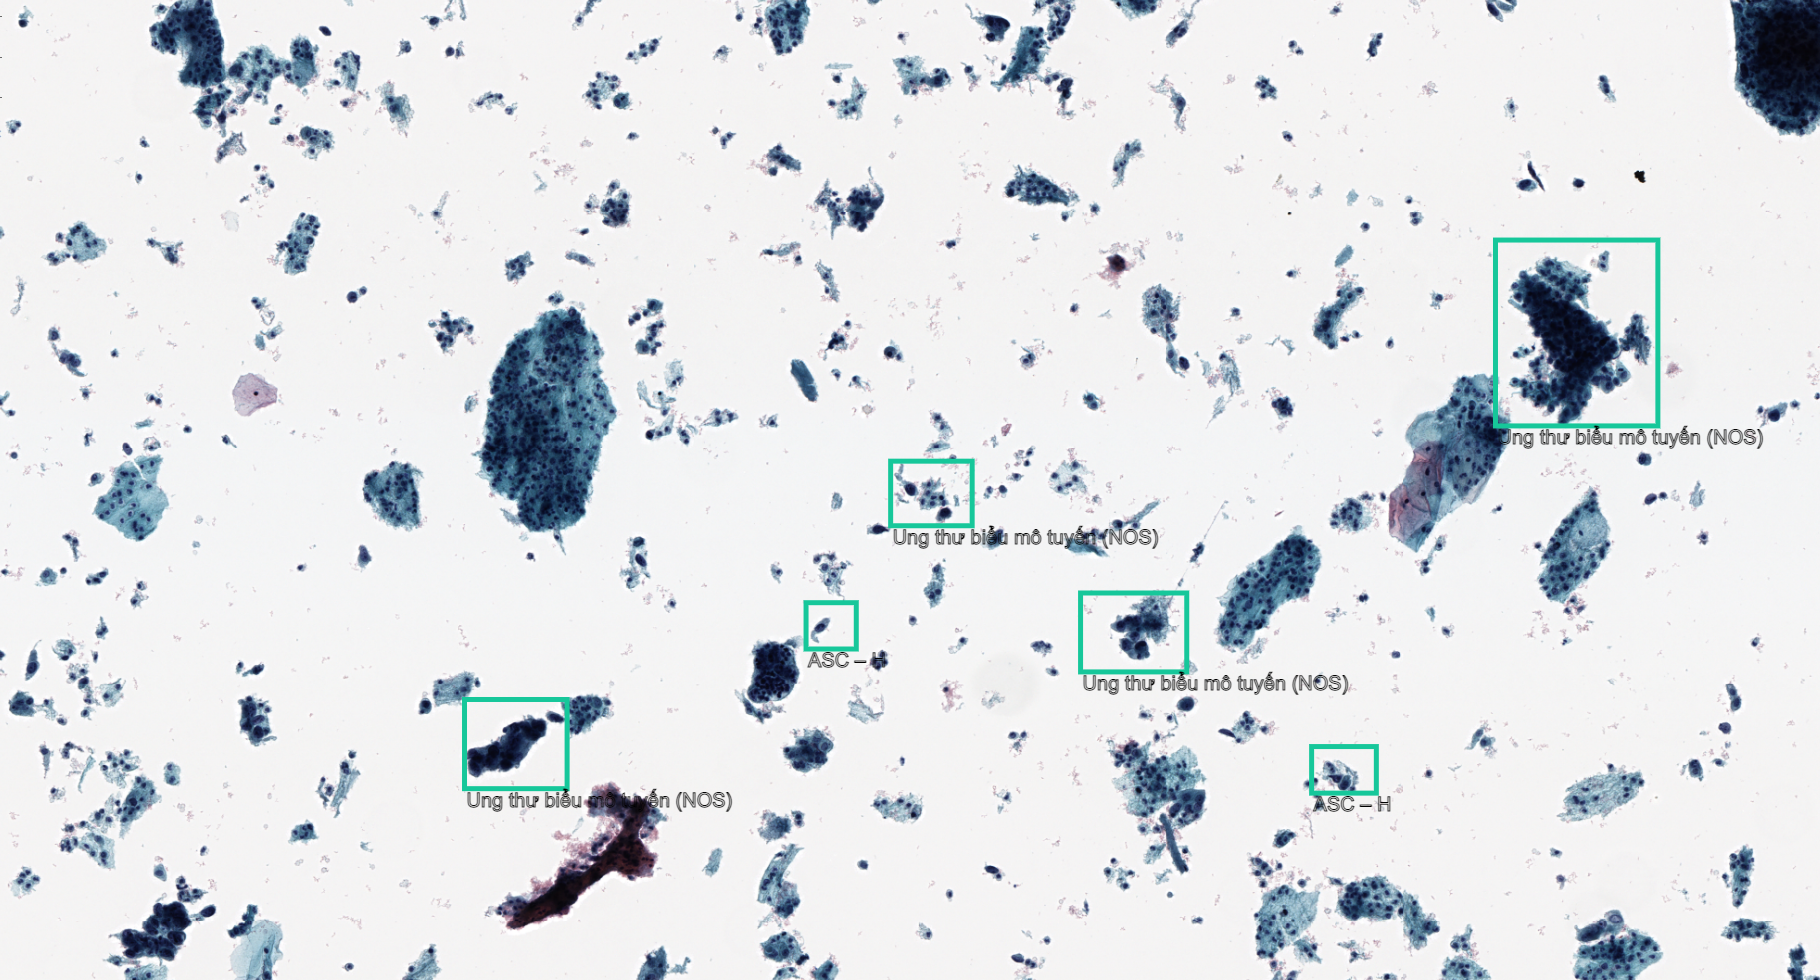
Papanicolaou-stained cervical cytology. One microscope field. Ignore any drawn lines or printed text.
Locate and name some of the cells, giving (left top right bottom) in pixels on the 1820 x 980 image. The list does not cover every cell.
- (99 886 226 978): high-grade squamous intraepithelial lesion (HSIL)
- (465 699 567 789): high-grade squamous intraepithelial lesion (HSIL)
- (806 603 856 649): LSIL
- (891 461 972 526): high-grade squamous intraepithelial lesion (HSIL)
- (1081 593 1187 672): high-grade squamous intraepithelial lesion (HSIL)
- (1312 747 1376 793): high-grade squamous intraepithelial lesion (HSIL)
- (1495 240 1658 426): high-grade squamous intraepithelial lesion (HSIL)